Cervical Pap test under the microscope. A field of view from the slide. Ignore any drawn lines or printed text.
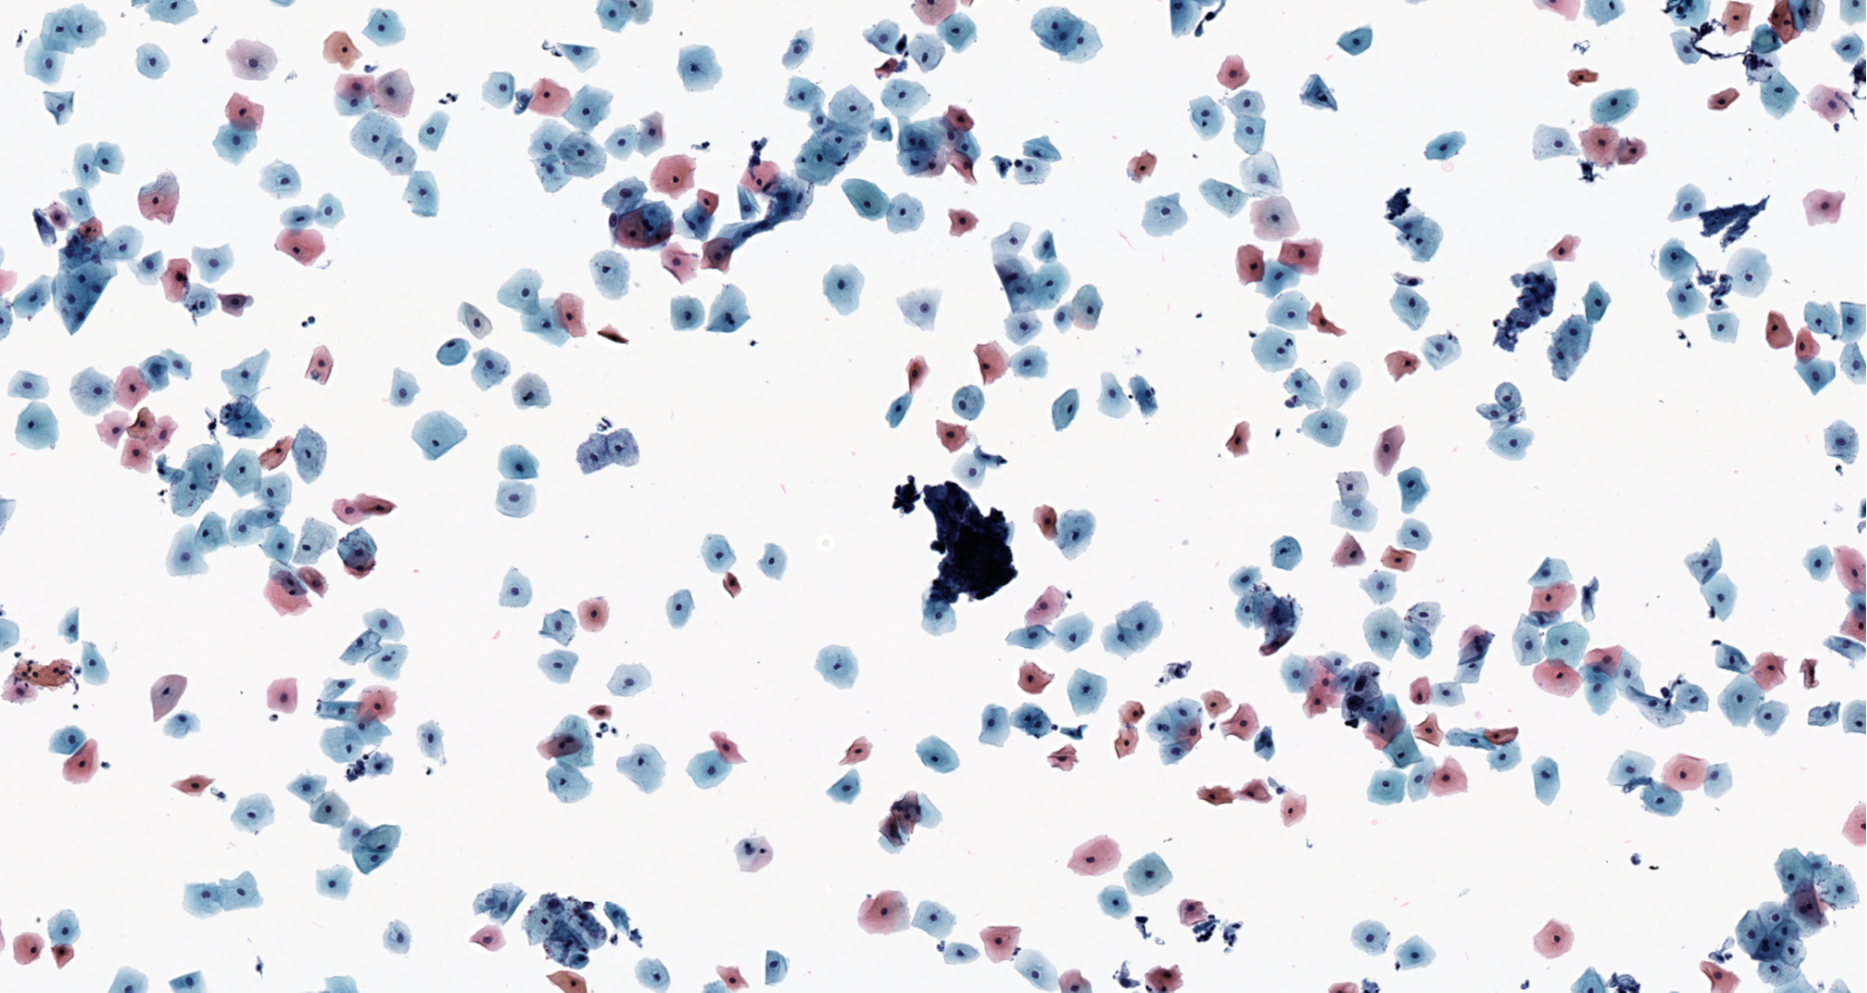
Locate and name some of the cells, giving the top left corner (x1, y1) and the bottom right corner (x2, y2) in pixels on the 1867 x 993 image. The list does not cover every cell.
Endocervical glandular cell(s) at x1=920, y1=467, x2=1031, y2=619
Endocervical glandular cell(s) at x1=1491, y1=255, x2=1566, y2=358